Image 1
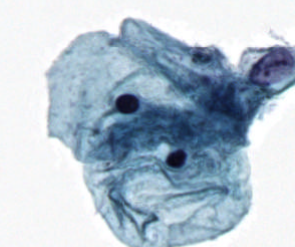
Pap test, light microscopy.
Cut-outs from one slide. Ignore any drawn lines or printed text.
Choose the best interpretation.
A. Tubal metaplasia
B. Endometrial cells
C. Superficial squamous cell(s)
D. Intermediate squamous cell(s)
C. Superficial squamous cell(s)
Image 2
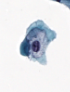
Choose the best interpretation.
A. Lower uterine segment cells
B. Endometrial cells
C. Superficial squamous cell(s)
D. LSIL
D. LSIL